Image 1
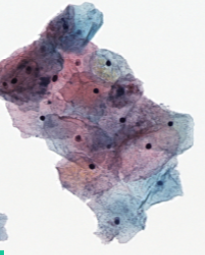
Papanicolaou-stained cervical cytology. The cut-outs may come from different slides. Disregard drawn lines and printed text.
This shows superficial squamous cell(s).
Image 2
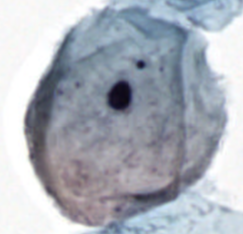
Superficial squamous cell(s). Category: normal cellular component.
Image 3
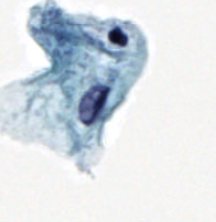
Read as intermediate squamous cell(s).
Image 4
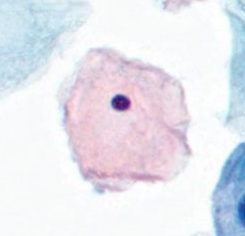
Superficial squamous cell(s).